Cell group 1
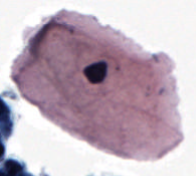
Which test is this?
Papanicolaou-stained cervical cytology.
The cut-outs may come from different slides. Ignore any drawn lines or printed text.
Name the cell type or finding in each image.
Superficial squamous cell(s).
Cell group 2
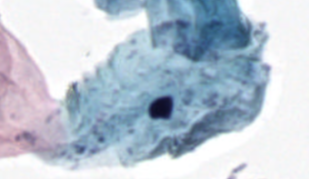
The finding here is superficial squamous cell(s).
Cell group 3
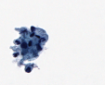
This shows neutrophil(s).
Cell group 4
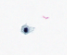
Read as neutrophil(s).
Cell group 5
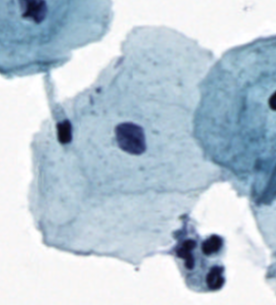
Intermediate squamous cell(s). Category: normal cellular component.
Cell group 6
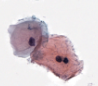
Seen here: superficial squamous cell(s) (category: normal cellular component).